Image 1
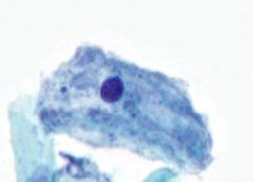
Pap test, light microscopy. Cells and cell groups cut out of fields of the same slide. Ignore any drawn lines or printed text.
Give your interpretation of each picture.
The finding here is shift in flora suggestive of bacterial vaginosis.
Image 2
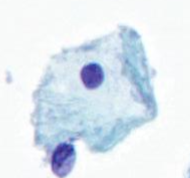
This shows intermediate squamous cell(s).
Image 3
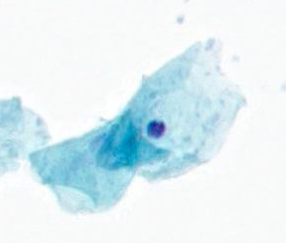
Seen here: superficial squamous cell(s) (category: normal cellular component).
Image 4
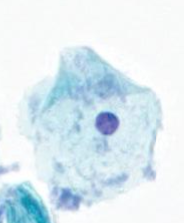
Read as intermediate squamous cell(s).
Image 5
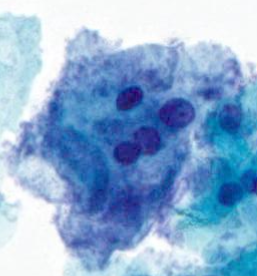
Interpretation: shift in flora suggestive of bacterial vaginosis.